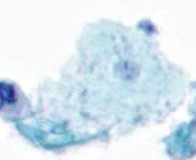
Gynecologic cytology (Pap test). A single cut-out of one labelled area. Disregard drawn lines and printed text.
This shows superficial squamous cell(s).